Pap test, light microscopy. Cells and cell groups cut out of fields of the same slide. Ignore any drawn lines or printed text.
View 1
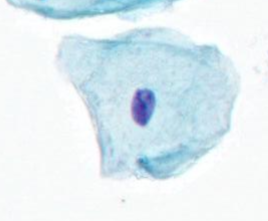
Superficial squamous cell(s). Category: normal cellular component.
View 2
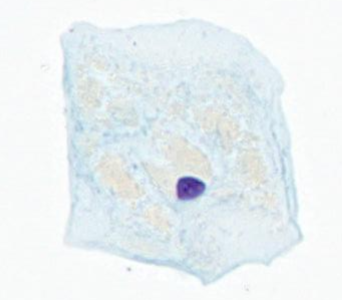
This shows intermediate squamous cell(s).
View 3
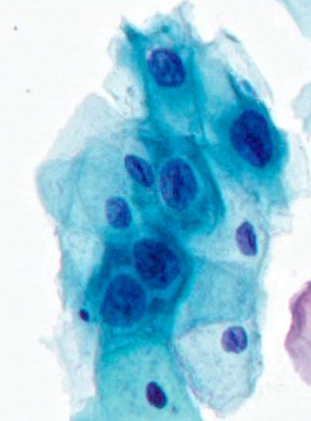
Read as ASC-US.
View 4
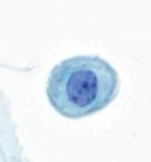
Interpretation: parabasal cell(s).
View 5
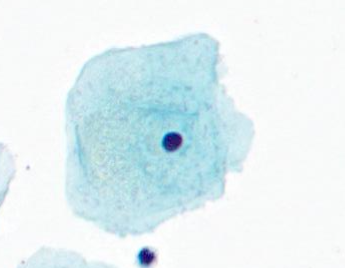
Superficial squamous cell(s). Category: normal cellular component.